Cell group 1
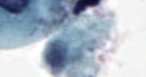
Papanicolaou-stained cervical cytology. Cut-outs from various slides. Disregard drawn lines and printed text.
{"finding": "Trichomonas vaginalis", "category": "organism"}
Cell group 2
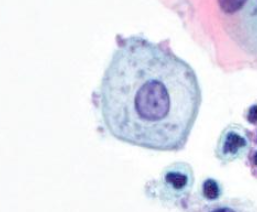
{"finding": "ASC-H", "category": "epithelial cell abnormality, squamous"}
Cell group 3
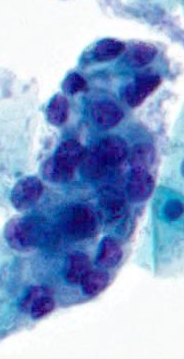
{"finding": "endocervical cell(s)", "category": "normal cellular component"}
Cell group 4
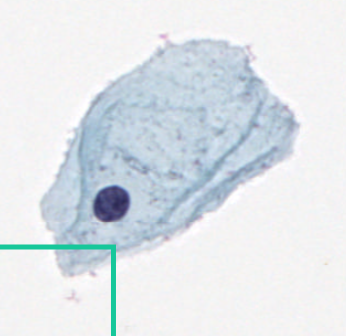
{"finding": "intermediate squamous cell(s)", "category": "normal cellular component"}
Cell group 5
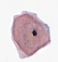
{"finding": "superficial squamous cell(s)", "category": "normal cellular component"}